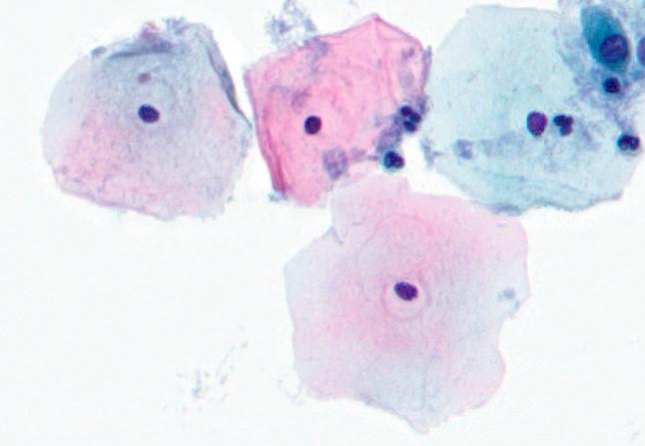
Gynecologic cytology (Pap test).
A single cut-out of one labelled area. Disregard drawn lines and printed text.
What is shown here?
Read as superficial squamous cell(s).